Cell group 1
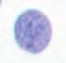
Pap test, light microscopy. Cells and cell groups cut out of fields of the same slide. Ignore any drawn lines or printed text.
{"finding": "lymphocyte(s)"}
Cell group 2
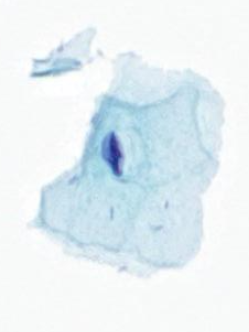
{"finding": "superficial squamous cell(s)", "category": "normal cellular component"}
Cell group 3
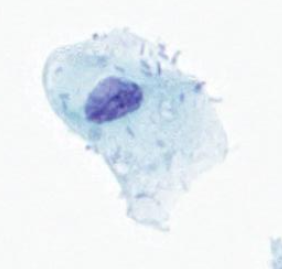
{"finding": "ASC-US", "category": "epithelial cell abnormality, squamous"}